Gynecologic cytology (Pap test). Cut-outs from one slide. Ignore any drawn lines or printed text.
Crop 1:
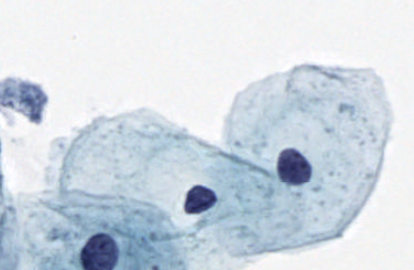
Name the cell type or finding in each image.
The finding here is intermediate squamous cell(s).
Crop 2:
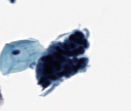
Seen here: endocervical cell(s) (category: normal cellular component).
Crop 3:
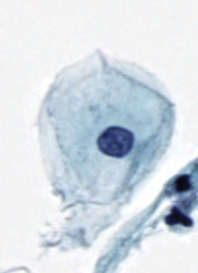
The finding here is intermediate squamous cell(s).